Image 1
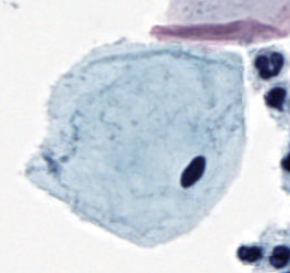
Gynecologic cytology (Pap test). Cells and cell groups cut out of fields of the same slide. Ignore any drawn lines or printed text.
Finding: superficial squamous cell(s)
Category: normal cellular component
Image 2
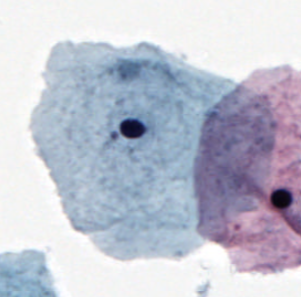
Finding: superficial squamous cell(s)
Category: normal cellular component
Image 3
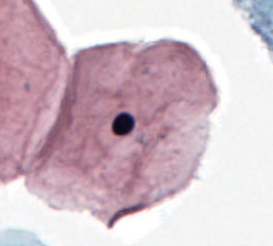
Finding: superficial squamous cell(s)
Category: normal cellular component
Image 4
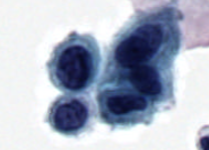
Finding: high-grade squamous intraepithelial lesion (HSIL)
Category: epithelial cell abnormality, squamous
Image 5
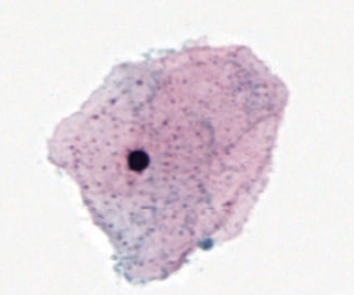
Finding: superficial squamous cell(s)
Category: normal cellular component